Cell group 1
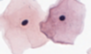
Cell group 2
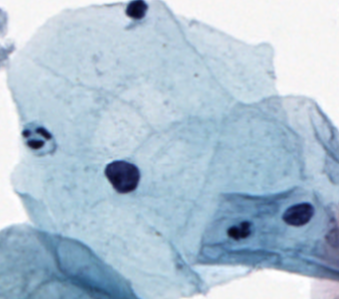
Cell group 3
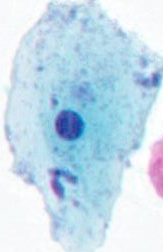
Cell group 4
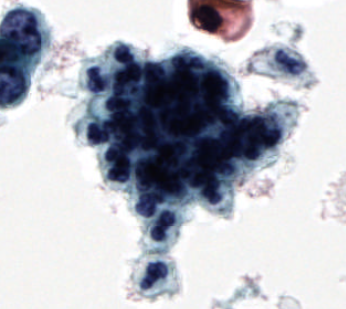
Gynecologic cytology (Pap test).
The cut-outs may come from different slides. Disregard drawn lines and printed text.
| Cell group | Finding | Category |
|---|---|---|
| 1 | superficial squamous cell(s) | normal cellular component |
| 2 | intermediate squamous cell(s) | normal cellular component |
| 3 | intermediate squamous cell(s) | normal cellular component |
| 4 | neutrophil(s) | - |